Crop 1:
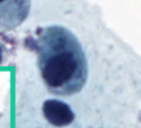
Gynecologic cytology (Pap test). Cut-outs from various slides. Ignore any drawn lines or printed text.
ASC-H. Category: epithelial cell abnormality, squamous.
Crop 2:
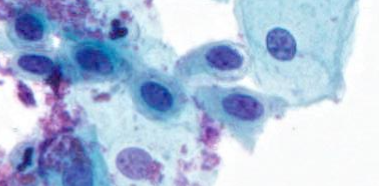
Seen here: parabasal cell(s) (category: normal cellular component).
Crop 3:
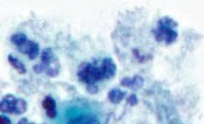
Read as polymorphonuclear neutrophil(s).
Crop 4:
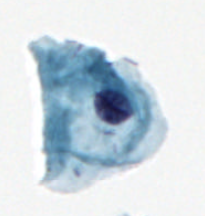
Seen here: intermediate squamous cell(s) (category: normal cellular component).
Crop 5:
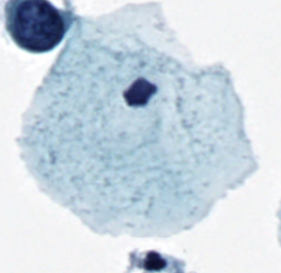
Superficial squamous cell(s). Category: normal cellular component.
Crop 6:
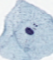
The finding here is intermediate squamous cell(s).
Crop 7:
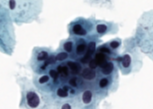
The finding here is low-grade squamous intraepithelial lesion (LSIL).
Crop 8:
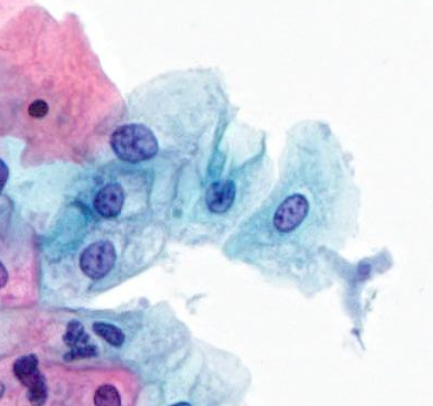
This shows intermediate squamous cell(s).